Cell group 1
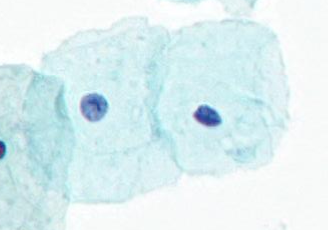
Gynecologic cytology (Pap test).
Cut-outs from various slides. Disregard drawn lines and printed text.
Intermediate squamous cell(s).
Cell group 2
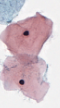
Seen here: superficial squamous cell(s) (category: normal cellular component).
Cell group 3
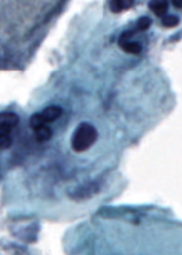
Superficial squamous cell(s). Category: normal cellular component.
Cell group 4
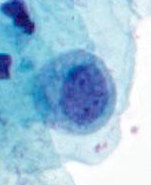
Seen here: ASC-H (category: epithelial cell abnormality, squamous).